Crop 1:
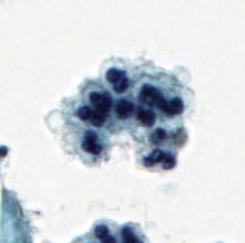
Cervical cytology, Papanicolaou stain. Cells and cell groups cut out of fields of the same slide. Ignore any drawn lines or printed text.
Finding: polymorphonuclear neutrophil(s)
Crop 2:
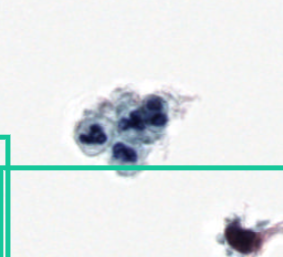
Finding: polymorphonuclear neutrophil(s)
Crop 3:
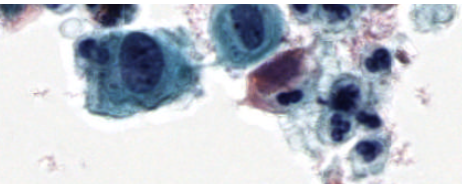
Finding: atypical squamous cells, cannot exclude HSIL (ASC-H)
Category: epithelial cell abnormality, squamous
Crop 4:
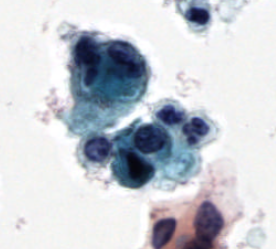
Finding: high-grade squamous intraepithelial lesion (HSIL)
Category: epithelial cell abnormality, squamous
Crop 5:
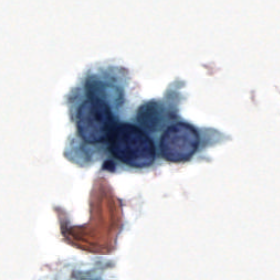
Finding: high-grade squamous intraepithelial lesion (HSIL)
Category: epithelial cell abnormality, squamous
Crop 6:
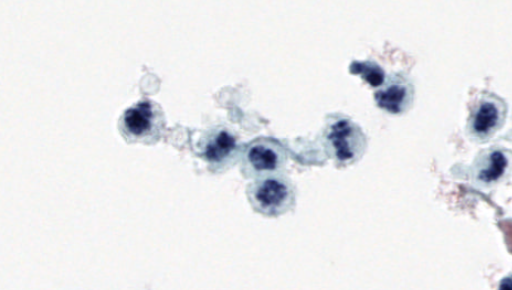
Finding: polymorphonuclear neutrophil(s)
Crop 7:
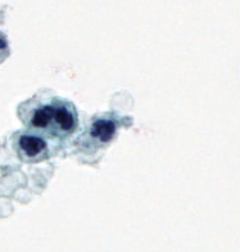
Finding: polymorphonuclear neutrophil(s)
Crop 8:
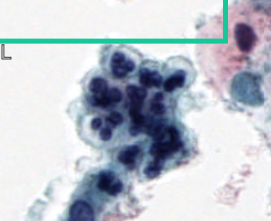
Finding: polymorphonuclear neutrophil(s)